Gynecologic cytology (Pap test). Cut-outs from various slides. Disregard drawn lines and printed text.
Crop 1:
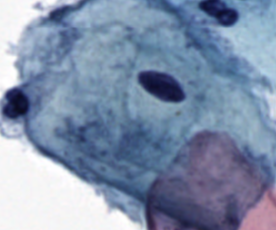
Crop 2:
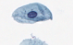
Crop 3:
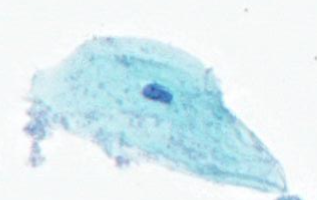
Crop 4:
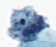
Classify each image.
Crop 1: superficial squamous cell(s)
Crop 2: squamous metaplasia
Crop 3: superficial squamous cell(s)
Crop 4: Gardnerella vaginalis (shift in flora suggestive of bacterial vaginosis)